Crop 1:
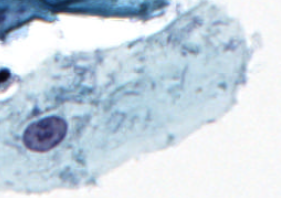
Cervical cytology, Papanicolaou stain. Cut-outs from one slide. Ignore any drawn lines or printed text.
Finding: intermediate squamous cell(s)
Category: normal cellular component
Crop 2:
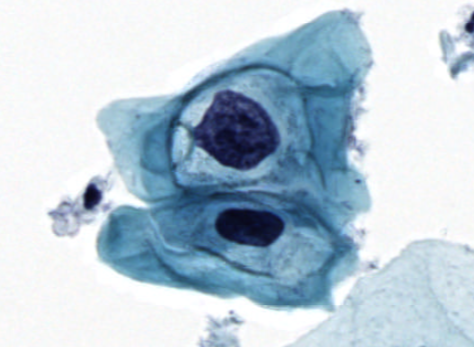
Finding: low-grade squamous intraepithelial lesion (LSIL)
Category: epithelial cell abnormality, squamous
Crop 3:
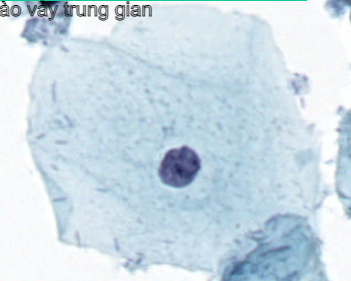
Finding: intermediate squamous cell(s)
Category: normal cellular component
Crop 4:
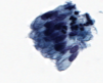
Finding: endocervical cell(s)
Category: normal cellular component
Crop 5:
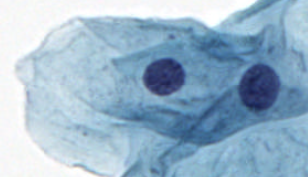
Finding: intermediate squamous cell(s)
Category: normal cellular component